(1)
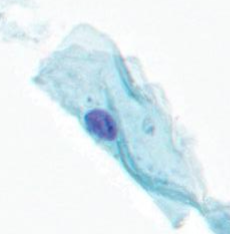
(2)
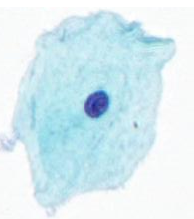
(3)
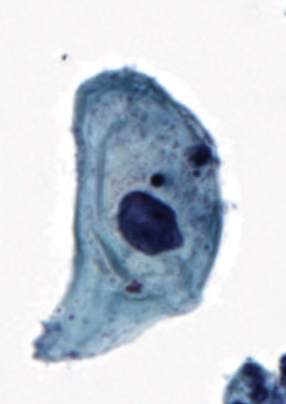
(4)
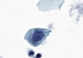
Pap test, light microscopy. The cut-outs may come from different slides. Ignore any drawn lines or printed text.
Image 1: intermediate squamous cell(s)
Image 2: intermediate squamous cell(s)
Image 3: atypical squamous cells of undetermined significance (ASC-US)
Image 4: atypical squamous cells of undetermined significance (ASC-US)